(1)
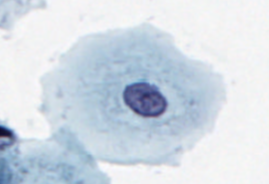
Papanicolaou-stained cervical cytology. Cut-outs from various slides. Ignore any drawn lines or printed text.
This shows intermediate squamous cell(s).
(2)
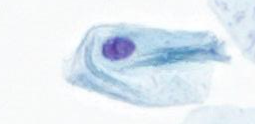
This shows low-grade squamous intraepithelial lesion (LSIL).